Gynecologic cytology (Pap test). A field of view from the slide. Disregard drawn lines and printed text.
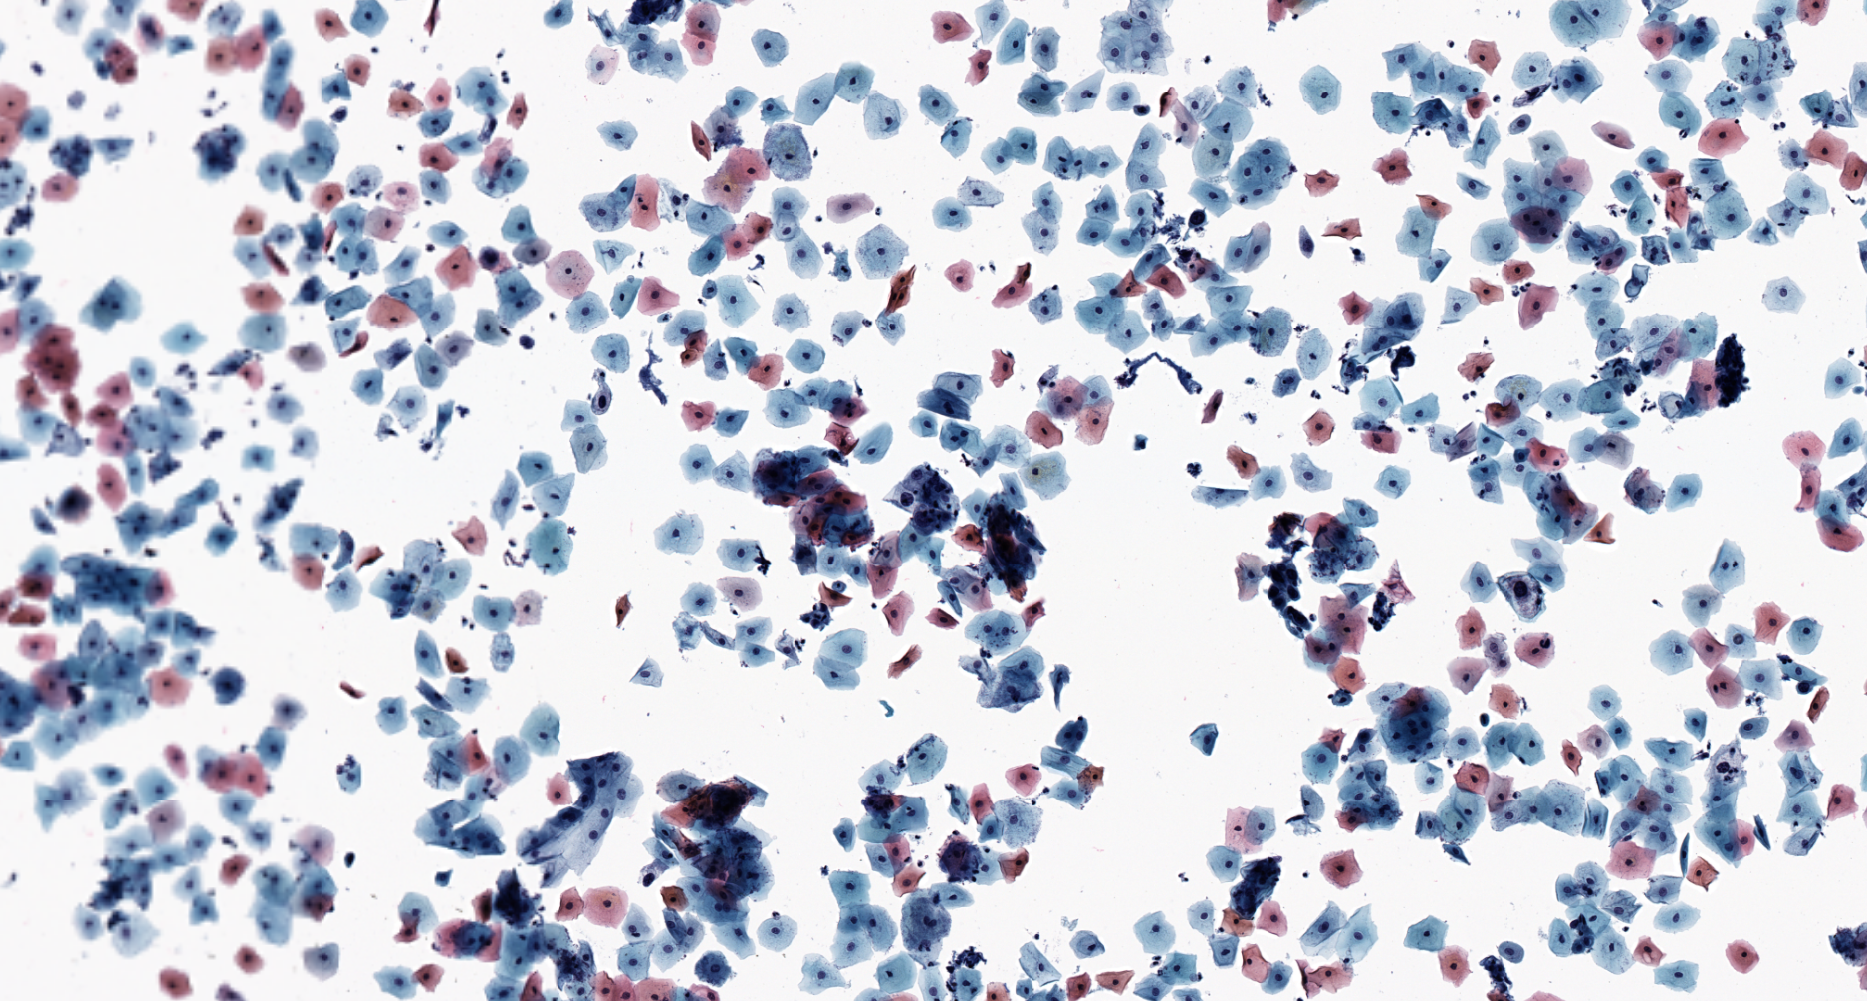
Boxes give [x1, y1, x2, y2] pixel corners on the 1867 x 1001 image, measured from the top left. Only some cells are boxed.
- [1489, 551, 1563, 640]: LSIL